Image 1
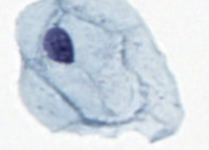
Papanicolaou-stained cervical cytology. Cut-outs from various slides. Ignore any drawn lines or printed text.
{"finding": "intermediate squamous cell(s)", "category": "normal cellular component"}
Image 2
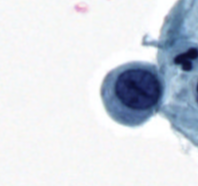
{"finding": "ASC-H", "category": "epithelial cell abnormality, squamous"}
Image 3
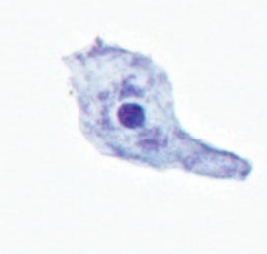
{"finding": "intermediate squamous cell(s)", "category": "normal cellular component"}
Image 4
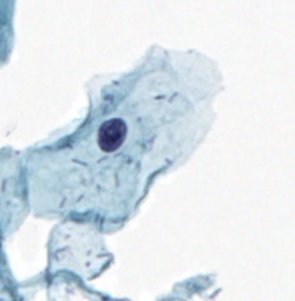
{"finding": "intermediate squamous cell(s)", "category": "normal cellular component"}
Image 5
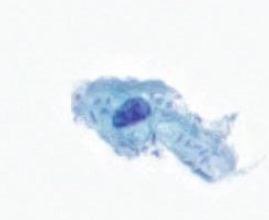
{"finding": "squamous metaplasia", "category": "non-neoplastic finding"}